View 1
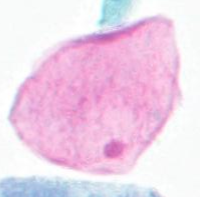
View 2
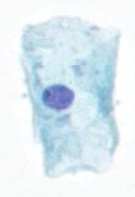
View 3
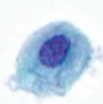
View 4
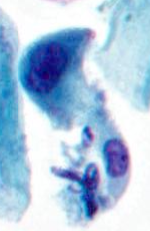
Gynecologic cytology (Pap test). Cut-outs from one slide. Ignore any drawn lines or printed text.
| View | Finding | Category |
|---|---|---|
| 1 | superficial squamous cell(s) | normal cellular component |
| 2 | intermediate squamous cell(s) | normal cellular component |
| 3 | atypical squamous cells of undetermined significance (ASC-US) | epithelial cell abnormality, squamous |
| 4 | endocervical glandular cell(s) | normal cellular component |